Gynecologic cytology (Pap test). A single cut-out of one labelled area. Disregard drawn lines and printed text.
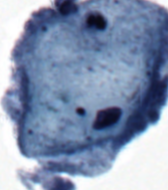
Interpretation: intermediate squamous cell(s).